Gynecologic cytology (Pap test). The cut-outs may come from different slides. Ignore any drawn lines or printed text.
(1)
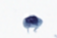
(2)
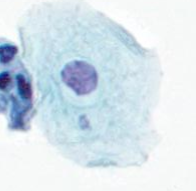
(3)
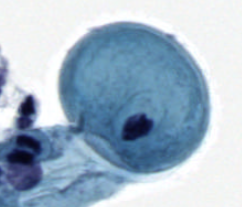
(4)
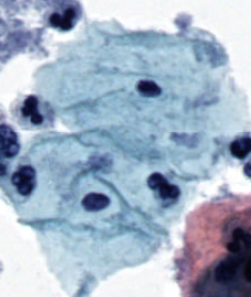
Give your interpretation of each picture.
Image 1: ASC-H
Image 2: intermediate squamous cell(s)
Image 3: intermediate squamous cell(s)
Image 4: superficial squamous cell(s)